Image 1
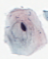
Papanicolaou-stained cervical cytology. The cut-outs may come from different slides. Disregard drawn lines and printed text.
Finding: superficial squamous cell(s)
Category: normal cellular component
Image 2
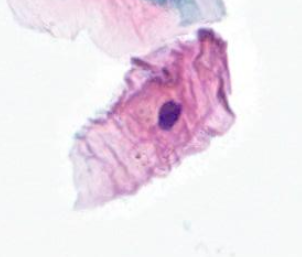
Finding: atypical squamous cells of undetermined significance (ASC-US)
Category: epithelial cell abnormality, squamous
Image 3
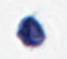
Finding: lymphocyte(s)
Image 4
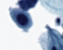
Finding: squamous metaplasia
Category: non-neoplastic finding
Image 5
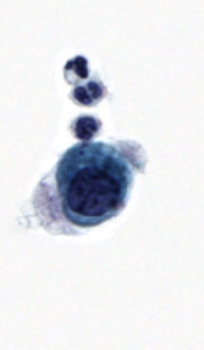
Finding: parabasal cell(s)
Category: normal cellular component